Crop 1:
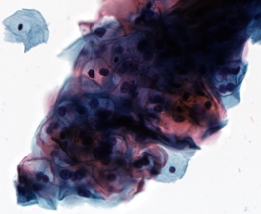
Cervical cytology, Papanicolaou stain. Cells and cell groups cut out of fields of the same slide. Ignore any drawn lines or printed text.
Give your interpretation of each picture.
LSIL.
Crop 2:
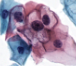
Read as LSIL.
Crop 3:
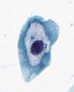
Read as LSIL.
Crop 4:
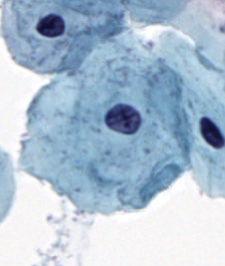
Read as intermediate squamous cell(s).
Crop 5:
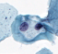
LSIL. Category: epithelial cell abnormality, squamous.
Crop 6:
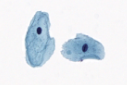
Read as intermediate squamous cell(s).
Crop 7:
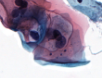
Interpretation: LSIL.
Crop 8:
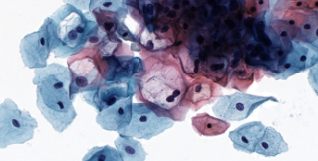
Interpretation: LSIL.